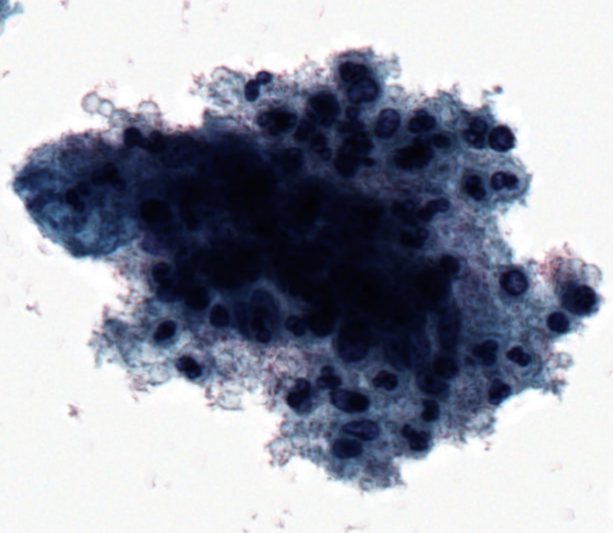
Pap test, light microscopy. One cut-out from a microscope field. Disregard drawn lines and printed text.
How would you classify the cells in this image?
Interpretation: polymorphonuclear neutrophil(s).